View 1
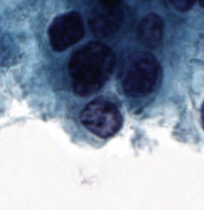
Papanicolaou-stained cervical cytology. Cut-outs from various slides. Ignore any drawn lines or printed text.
Finding: LSIL
Category: epithelial cell abnormality, squamous
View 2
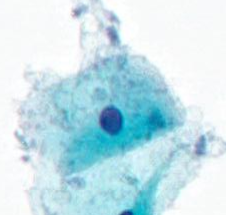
Finding: Gardnerella vaginalis
Category: organism
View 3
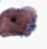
Finding: superficial squamous cell(s)
Category: normal cellular component